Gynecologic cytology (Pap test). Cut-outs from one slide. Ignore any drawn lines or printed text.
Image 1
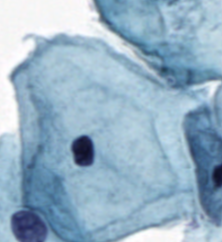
Superficial squamous cell(s).
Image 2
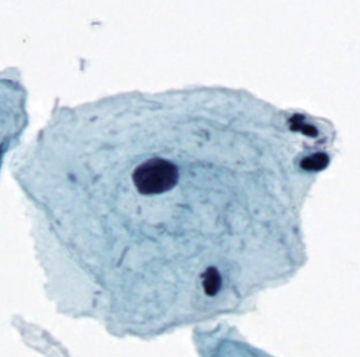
The finding here is intermediate squamous cell(s).
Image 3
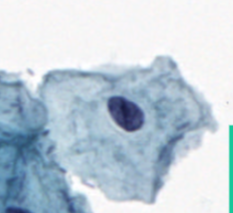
Intermediate squamous cell(s).
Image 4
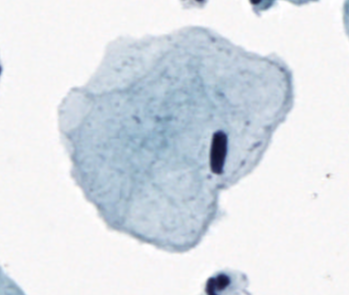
Read as superficial squamous cell(s).